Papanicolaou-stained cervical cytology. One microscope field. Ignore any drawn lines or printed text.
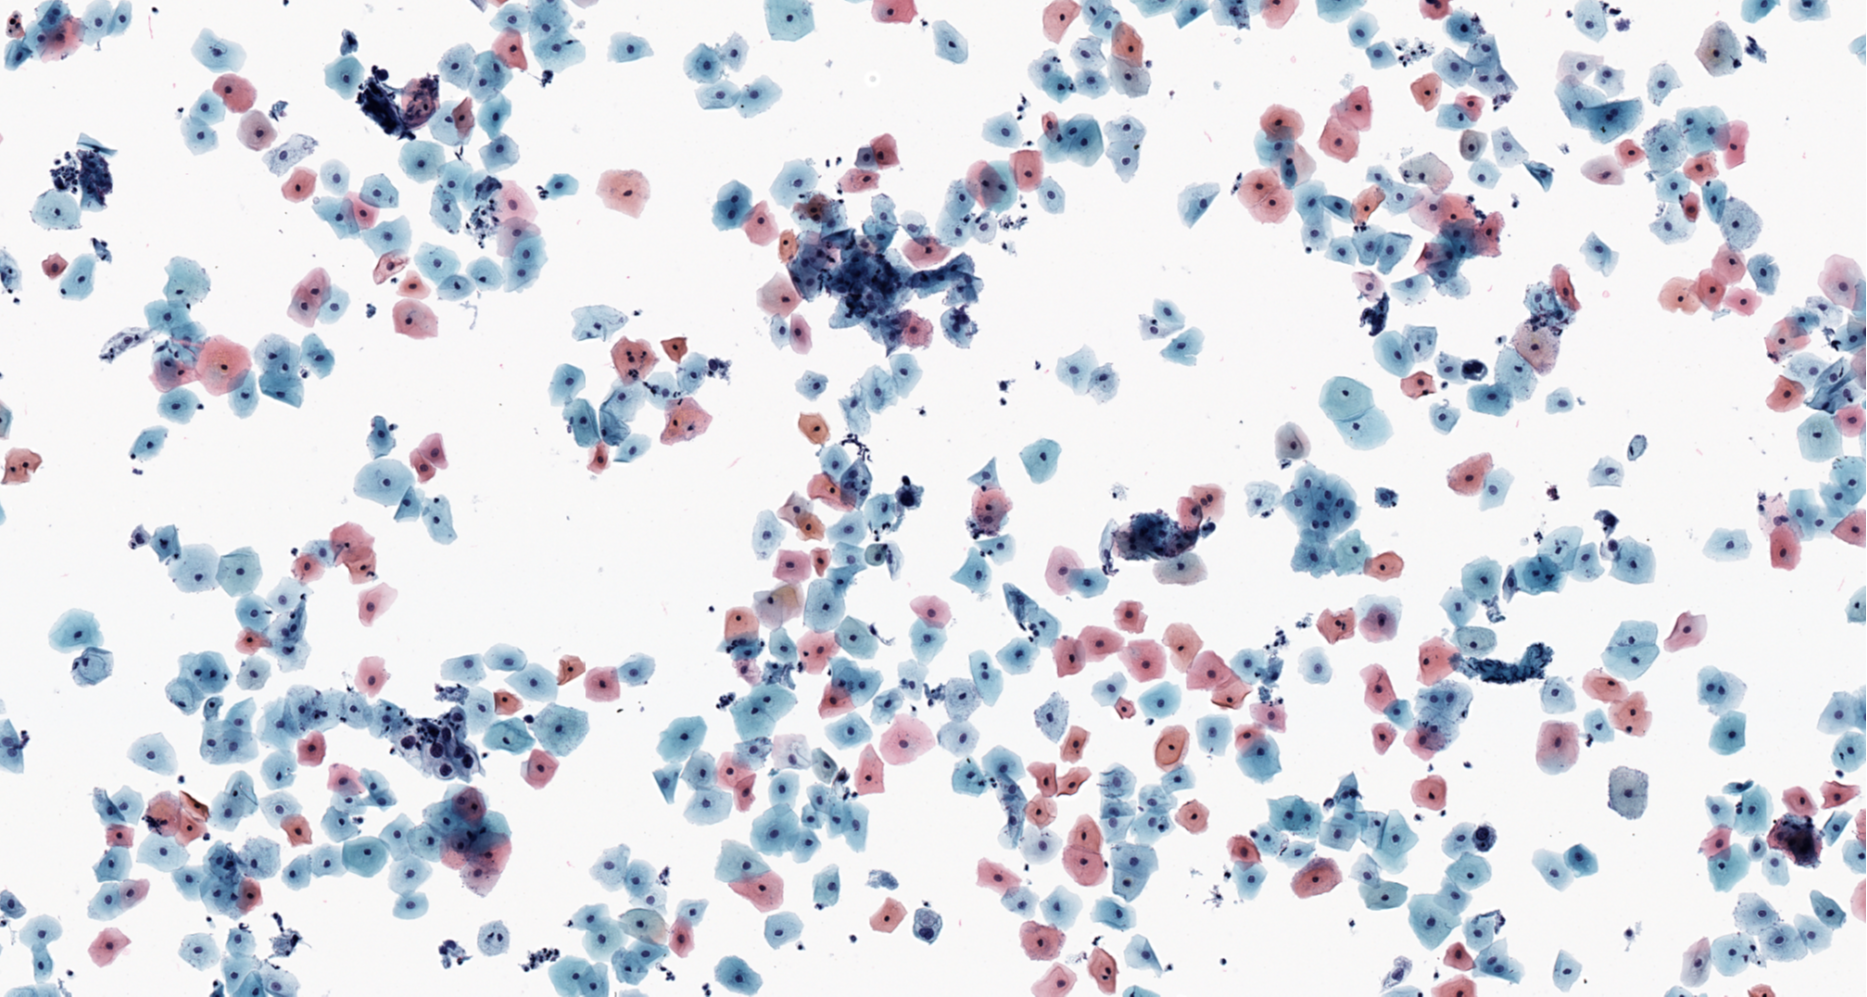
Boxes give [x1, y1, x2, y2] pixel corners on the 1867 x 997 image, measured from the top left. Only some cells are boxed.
- [903, 896, 965, 957]: LSIL